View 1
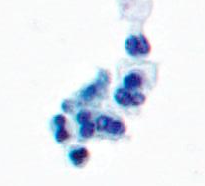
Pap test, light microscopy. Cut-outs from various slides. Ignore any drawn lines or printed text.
Interpretation: neutrophil(s).
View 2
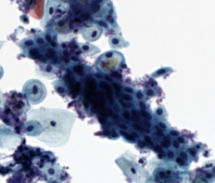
Interpretation: atypical squamous cells, cannot exclude HSIL (ASC-H).
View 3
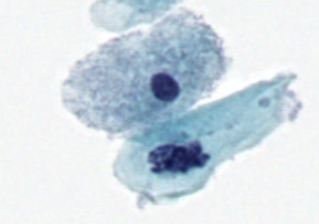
Read as Gardnerella vaginalis (shift in flora suggestive of bacterial vaginosis).